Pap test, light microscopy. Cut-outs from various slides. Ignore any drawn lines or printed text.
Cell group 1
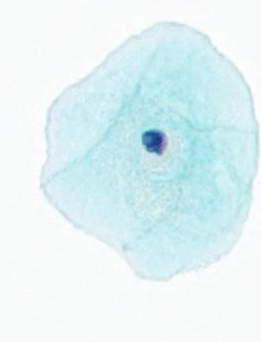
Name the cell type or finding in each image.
Interpretation: intermediate squamous cell(s).
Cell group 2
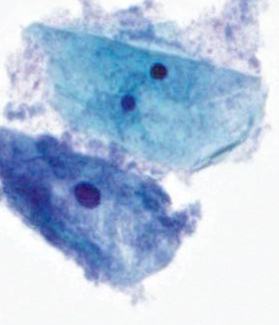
Read as shift in flora suggestive of bacterial vaginosis.
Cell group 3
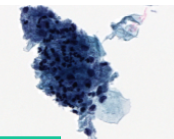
Read as neutrophil(s).
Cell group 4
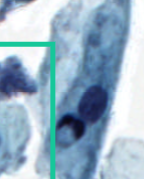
This shows intermediate squamous cell(s).
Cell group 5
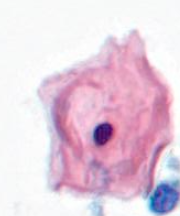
Superficial squamous cell(s). Category: normal cellular component.